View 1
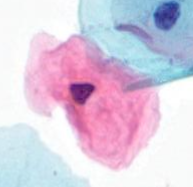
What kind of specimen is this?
Pap test, light microscopy.
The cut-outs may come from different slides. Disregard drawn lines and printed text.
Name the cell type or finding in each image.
The finding here is superficial squamous cell(s).
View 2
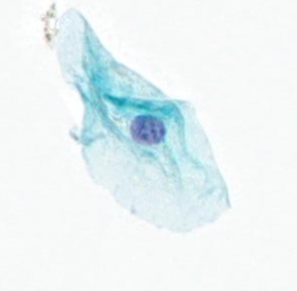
The finding here is intermediate squamous cell(s).
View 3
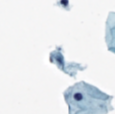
Interpretation: Trichomonas vaginalis.